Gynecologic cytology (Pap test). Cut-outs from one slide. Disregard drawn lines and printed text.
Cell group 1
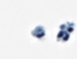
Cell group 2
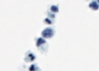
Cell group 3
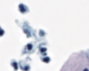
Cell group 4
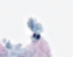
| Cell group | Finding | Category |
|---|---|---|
| 1 | Trichomonas vaginalis | organism |
| 2 | Trichomonas vaginalis | organism |
| 3 | Trichomonas vaginalis | organism |
| 4 | Trichomonas vaginalis | organism |